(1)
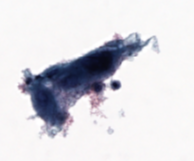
Gynecologic cytology (Pap test).
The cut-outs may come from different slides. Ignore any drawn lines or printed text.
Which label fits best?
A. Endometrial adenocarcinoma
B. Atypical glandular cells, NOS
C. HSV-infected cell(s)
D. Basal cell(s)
C. HSV-infected cell(s)
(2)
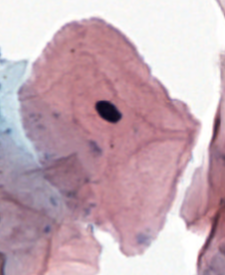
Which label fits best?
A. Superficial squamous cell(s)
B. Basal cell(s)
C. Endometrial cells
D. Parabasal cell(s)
A. Superficial squamous cell(s)
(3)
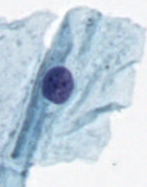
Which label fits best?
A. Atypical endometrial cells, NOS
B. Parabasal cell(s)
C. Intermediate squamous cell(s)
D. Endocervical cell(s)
C. Intermediate squamous cell(s)